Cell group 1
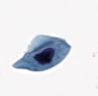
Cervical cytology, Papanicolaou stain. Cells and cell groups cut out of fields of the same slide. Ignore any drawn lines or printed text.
Finding: atypical squamous cells, cannot exclude HSIL (ASC-H)
Category: epithelial cell abnormality, squamous
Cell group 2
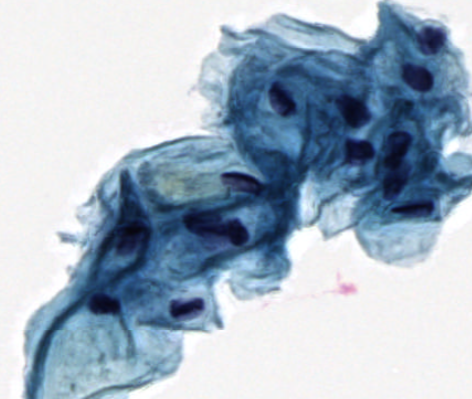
Finding: intermediate squamous cell(s)
Category: normal cellular component
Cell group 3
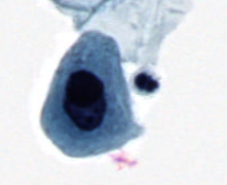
Finding: atypical squamous cells, cannot exclude HSIL (ASC-H)
Category: epithelial cell abnormality, squamous
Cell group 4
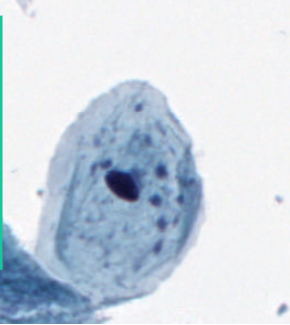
Finding: intermediate squamous cell(s)
Category: normal cellular component
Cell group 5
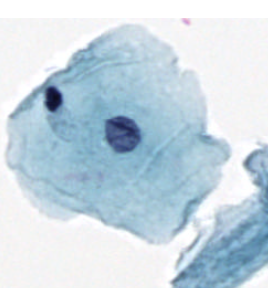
Finding: intermediate squamous cell(s)
Category: normal cellular component
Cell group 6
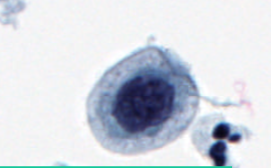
Finding: atypical squamous cells, cannot exclude HSIL (ASC-H)
Category: epithelial cell abnormality, squamous